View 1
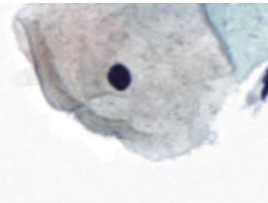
Cervical cytology, Papanicolaou stain.
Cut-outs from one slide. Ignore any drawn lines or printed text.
Superficial squamous cell(s).
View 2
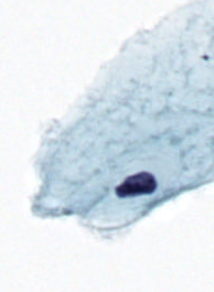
Intermediate squamous cell(s).
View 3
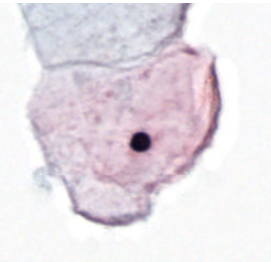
Superficial squamous cell(s). Category: normal cellular component.
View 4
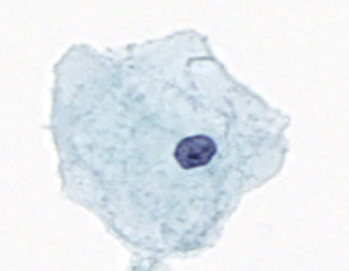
This shows intermediate squamous cell(s).
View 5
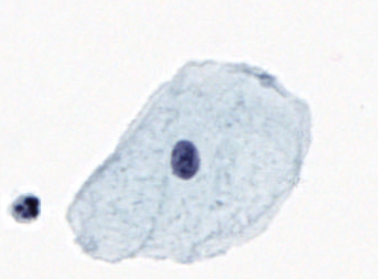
Seen here: intermediate squamous cell(s) (category: normal cellular component).